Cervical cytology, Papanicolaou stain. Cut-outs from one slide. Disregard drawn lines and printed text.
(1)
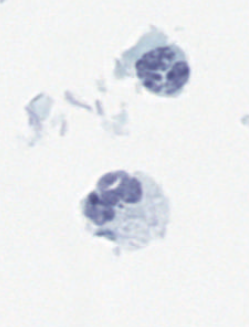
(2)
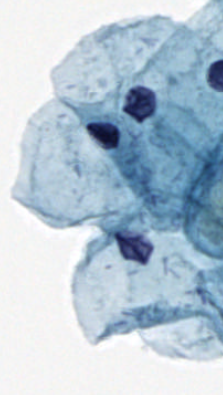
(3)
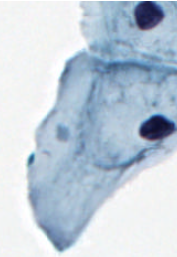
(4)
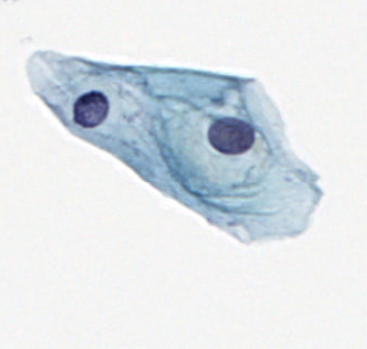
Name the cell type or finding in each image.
Image 1: polymorphonuclear neutrophil(s)
Image 2: intermediate squamous cell(s)
Image 3: intermediate squamous cell(s)
Image 4: intermediate squamous cell(s)